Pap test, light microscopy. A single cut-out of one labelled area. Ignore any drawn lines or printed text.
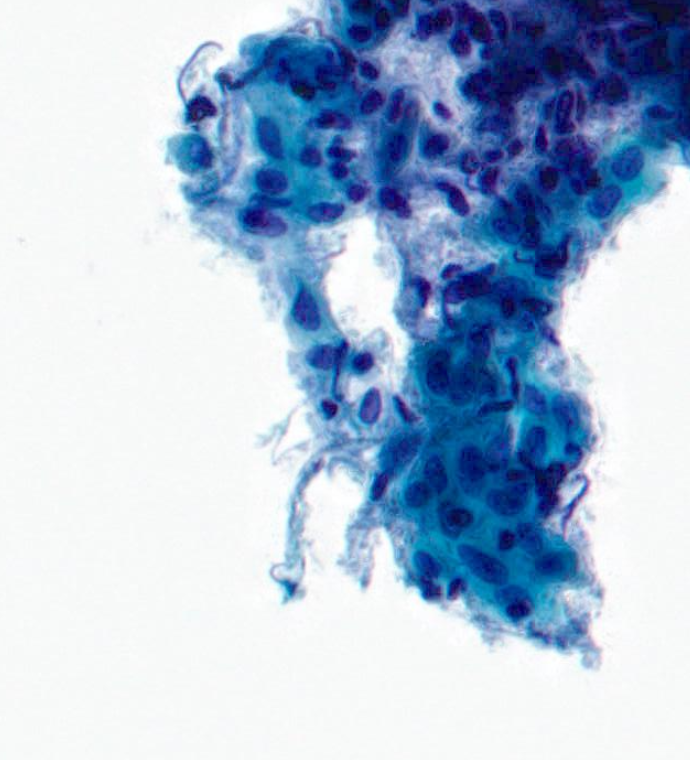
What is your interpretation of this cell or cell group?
Parabasal cell(s). Category: normal cellular component.